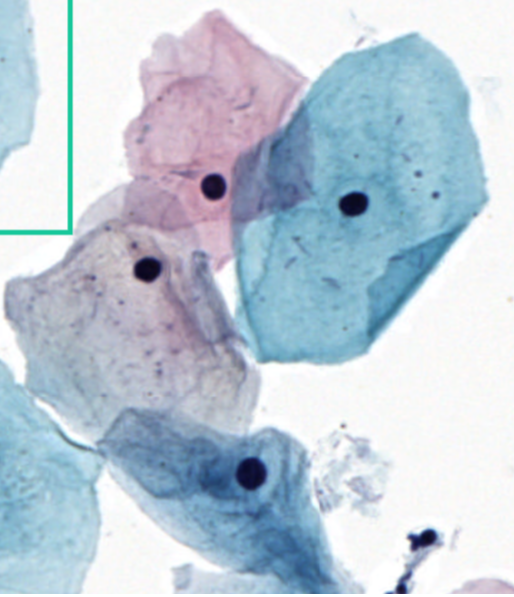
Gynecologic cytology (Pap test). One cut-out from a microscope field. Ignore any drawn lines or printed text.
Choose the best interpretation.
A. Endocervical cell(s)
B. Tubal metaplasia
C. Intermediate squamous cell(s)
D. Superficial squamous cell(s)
D. Superficial squamous cell(s)